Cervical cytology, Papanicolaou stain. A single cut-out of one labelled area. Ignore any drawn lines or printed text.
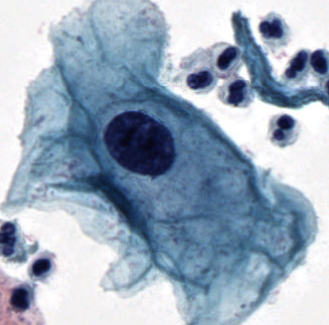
ASC-US. Category: epithelial cell abnormality, squamous.